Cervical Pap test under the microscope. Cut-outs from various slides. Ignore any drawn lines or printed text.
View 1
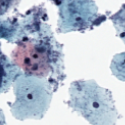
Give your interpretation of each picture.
Gardnerella vaginalis (shift in flora suggestive of bacterial vaginosis). Category: organism.
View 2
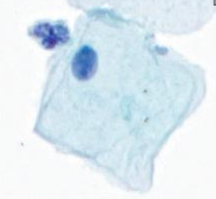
Read as intermediate squamous cell(s).
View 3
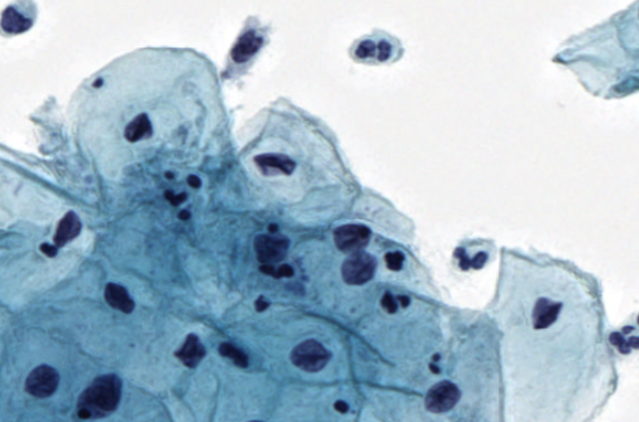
This shows intermediate squamous cell(s).
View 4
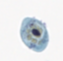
The finding here is parabasal cell(s).